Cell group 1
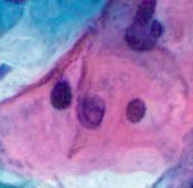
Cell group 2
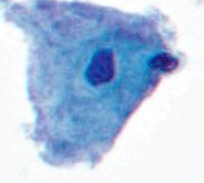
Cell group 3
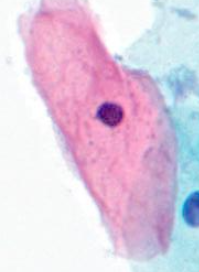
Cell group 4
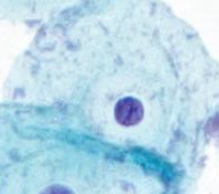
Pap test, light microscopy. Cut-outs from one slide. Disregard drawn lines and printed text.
Cell group 1: superficial squamous cell(s)
Cell group 2: shift in flora suggestive of bacterial vaginosis
Cell group 3: superficial squamous cell(s)
Cell group 4: shift in flora suggestive of bacterial vaginosis